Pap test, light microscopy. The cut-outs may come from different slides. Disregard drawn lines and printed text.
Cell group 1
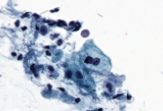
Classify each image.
This shows polymorphonuclear neutrophil(s).
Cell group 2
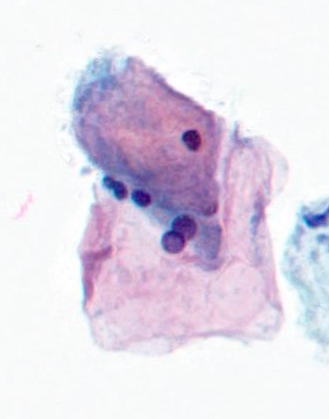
Interpretation: superficial squamous cell(s).